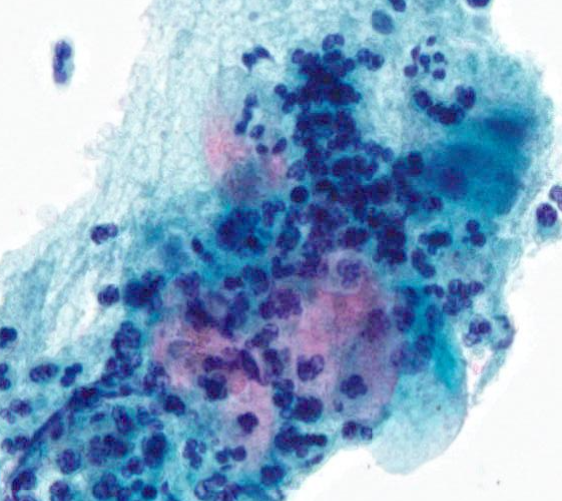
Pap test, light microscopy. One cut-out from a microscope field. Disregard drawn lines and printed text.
This shows neutrophil(s).